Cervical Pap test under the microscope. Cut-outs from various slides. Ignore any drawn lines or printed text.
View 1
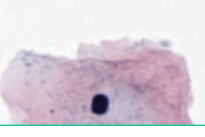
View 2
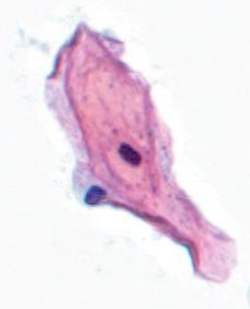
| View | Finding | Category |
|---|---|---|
| 1 | superficial squamous cell(s) | normal cellular component |
| 2 | superficial squamous cell(s) | normal cellular component |